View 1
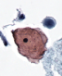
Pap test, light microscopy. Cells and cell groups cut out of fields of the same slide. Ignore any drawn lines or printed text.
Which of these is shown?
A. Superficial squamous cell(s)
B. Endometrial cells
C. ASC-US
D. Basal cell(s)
A. Superficial squamous cell(s)
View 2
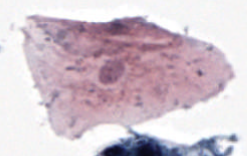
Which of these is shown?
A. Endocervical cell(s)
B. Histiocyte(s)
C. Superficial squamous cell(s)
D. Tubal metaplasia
C. Superficial squamous cell(s)
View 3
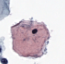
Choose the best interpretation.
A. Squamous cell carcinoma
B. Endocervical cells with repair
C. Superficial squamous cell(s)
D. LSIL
C. Superficial squamous cell(s)